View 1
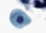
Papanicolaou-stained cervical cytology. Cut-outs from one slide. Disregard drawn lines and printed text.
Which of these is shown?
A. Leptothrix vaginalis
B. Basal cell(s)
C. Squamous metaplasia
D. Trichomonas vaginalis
C. Squamous metaplasia
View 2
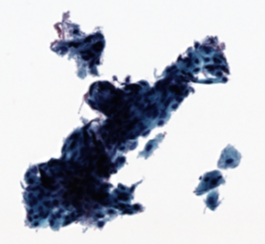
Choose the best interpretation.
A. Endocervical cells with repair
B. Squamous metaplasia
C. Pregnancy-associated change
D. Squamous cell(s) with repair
B. Squamous metaplasia